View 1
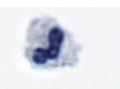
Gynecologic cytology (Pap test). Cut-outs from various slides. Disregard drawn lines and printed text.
Finding: neutrophil(s)
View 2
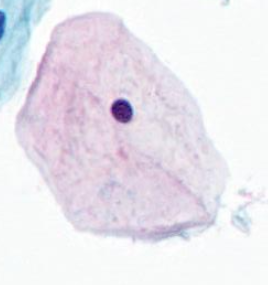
Finding: superficial squamous cell(s)
Category: normal cellular component
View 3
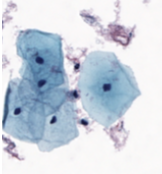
Finding: intermediate squamous cell(s)
Category: normal cellular component
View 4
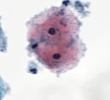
Finding: Gardnerella vaginalis
Category: organism
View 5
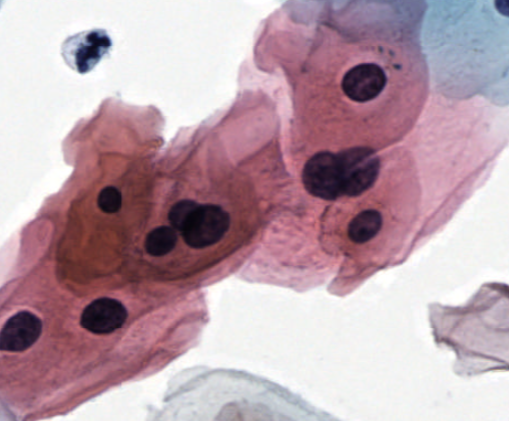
Finding: LSIL
Category: epithelial cell abnormality, squamous